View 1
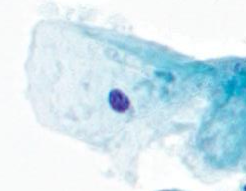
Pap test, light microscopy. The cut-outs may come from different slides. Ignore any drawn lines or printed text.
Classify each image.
Read as intermediate squamous cell(s).
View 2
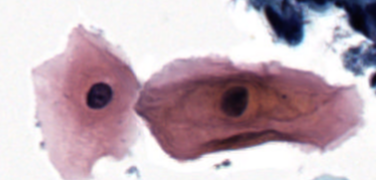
This shows ASC-US.